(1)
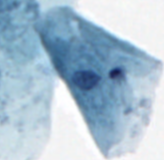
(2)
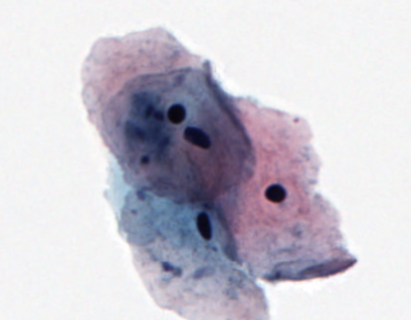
Papanicolaou-stained cervical cytology.
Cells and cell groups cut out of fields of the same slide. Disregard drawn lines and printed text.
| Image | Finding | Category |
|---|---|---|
| 1 | intermediate squamous cell(s) | normal cellular component |
| 2 | superficial squamous cell(s) | normal cellular component |